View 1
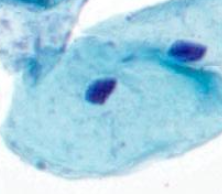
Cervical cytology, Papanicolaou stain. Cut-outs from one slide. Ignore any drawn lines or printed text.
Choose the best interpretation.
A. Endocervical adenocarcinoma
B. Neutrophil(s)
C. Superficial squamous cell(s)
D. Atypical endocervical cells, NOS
C. Superficial squamous cell(s)
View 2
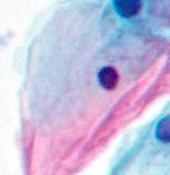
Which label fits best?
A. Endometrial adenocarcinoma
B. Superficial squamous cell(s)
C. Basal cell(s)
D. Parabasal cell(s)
B. Superficial squamous cell(s)
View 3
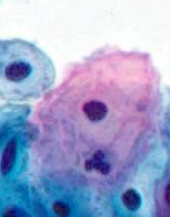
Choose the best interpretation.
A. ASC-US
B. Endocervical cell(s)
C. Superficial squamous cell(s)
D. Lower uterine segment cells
C. Superficial squamous cell(s)